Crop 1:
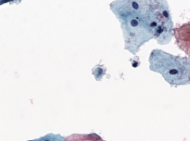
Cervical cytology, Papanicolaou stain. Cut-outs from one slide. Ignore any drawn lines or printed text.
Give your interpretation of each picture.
The finding here is Trichomonas vaginalis.
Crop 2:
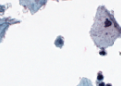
This shows Trichomonas vaginalis.
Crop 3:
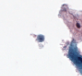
Trichomonas vaginalis.
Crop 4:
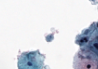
Read as Trichomonas vaginalis.